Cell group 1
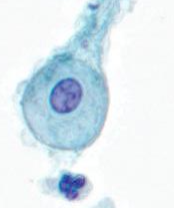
Papanicolaou-stained cervical cytology.
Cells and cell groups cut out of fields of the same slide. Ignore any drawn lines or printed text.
{"finding": "parabasal cell(s)", "category": "normal cellular component"}
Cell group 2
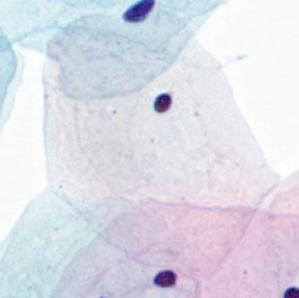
{"finding": "superficial squamous cell(s)", "category": "normal cellular component"}
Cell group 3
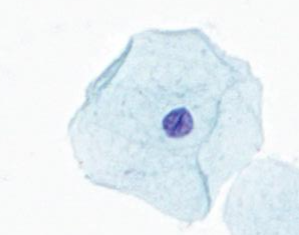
{"finding": "intermediate squamous cell(s)", "category": "normal cellular component"}